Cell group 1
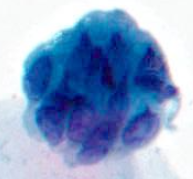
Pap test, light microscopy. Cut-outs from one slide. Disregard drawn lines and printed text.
The finding here is endocervical cell(s).
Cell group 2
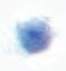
Trichomonas vaginalis.
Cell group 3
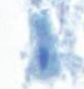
Trichomonas vaginalis.